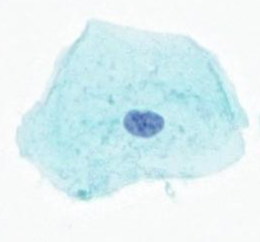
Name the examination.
Cervical cytology, Papanicolaou stain.
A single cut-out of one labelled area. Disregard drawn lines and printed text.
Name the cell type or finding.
Intermediate squamous cell(s). Category: normal cellular component.